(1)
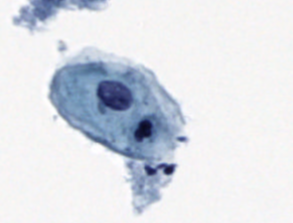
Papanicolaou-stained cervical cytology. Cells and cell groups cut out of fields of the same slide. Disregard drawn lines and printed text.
{"finding": "intermediate squamous cell(s)", "category": "normal cellular component"}
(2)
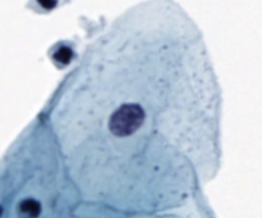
{"finding": "intermediate squamous cell(s)", "category": "normal cellular component"}
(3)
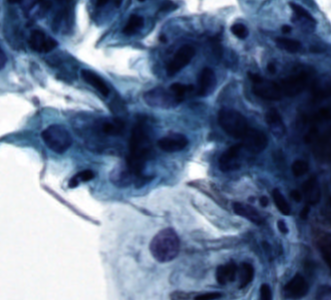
{"finding": "Candida spp.", "category": "organism"}
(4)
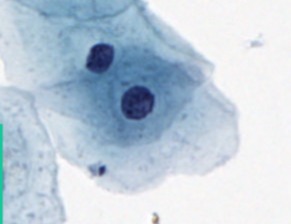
{"finding": "intermediate squamous cell(s)", "category": "normal cellular component"}
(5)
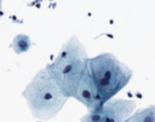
{"finding": "intermediate squamous cell(s)", "category": "normal cellular component"}
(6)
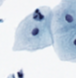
{"finding": "intermediate squamous cell(s)", "category": "normal cellular component"}
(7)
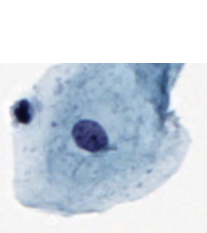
{"finding": "intermediate squamous cell(s)", "category": "normal cellular component"}
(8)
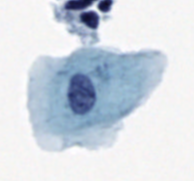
{"finding": "intermediate squamous cell(s)", "category": "normal cellular component"}